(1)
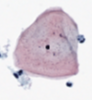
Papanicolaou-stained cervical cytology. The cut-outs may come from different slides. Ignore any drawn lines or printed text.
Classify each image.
Read as superficial squamous cell(s).
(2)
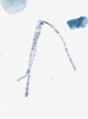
Interpretation: fungal organisms morphologically consistent with Candida spp.
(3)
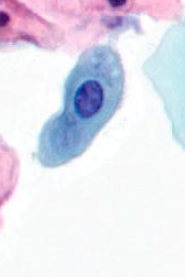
The finding here is squamous metaplasia.
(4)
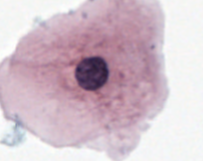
Superficial squamous cell(s).
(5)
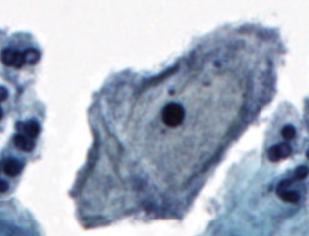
Superficial squamous cell(s).
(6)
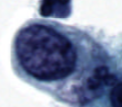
Interpretation: atypical squamous cells, cannot exclude HSIL (ASC-H).
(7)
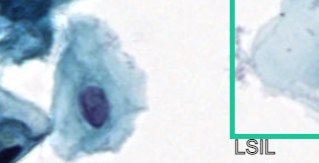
Intermediate squamous cell(s). Category: normal cellular component.
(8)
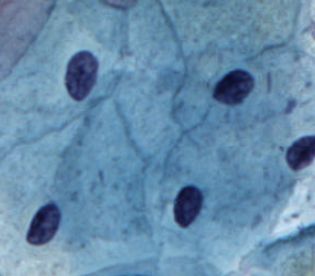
The finding here is intermediate squamous cell(s).